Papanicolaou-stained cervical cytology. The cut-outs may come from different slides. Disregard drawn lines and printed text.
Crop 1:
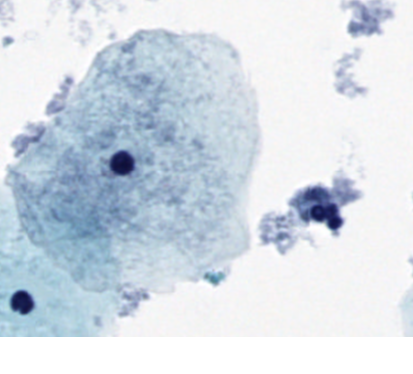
Finding: Gardnerella vaginalis (shift in flora suggestive of bacterial vaginosis)
Category: organism
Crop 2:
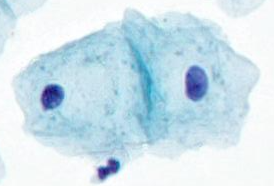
Finding: intermediate squamous cell(s)
Category: normal cellular component
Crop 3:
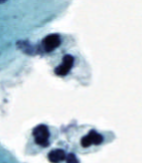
Finding: polymorphonuclear neutrophil(s)